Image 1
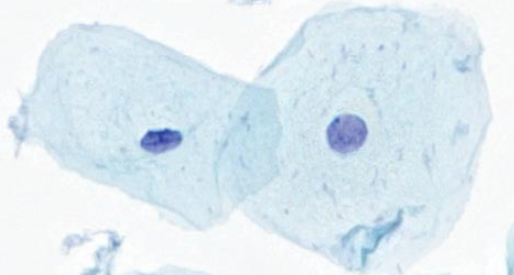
Cervical cytology, Papanicolaou stain.
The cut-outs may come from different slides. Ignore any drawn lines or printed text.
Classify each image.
Read as intermediate squamous cell(s).
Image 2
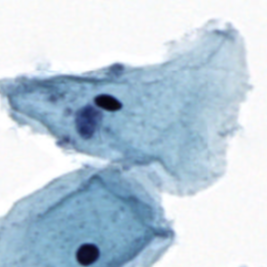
Interpretation: superficial squamous cell(s).
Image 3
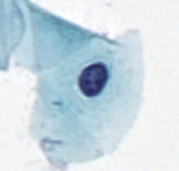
Read as intermediate squamous cell(s).
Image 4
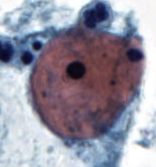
This shows superficial squamous cell(s).
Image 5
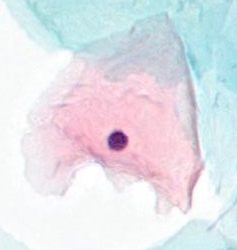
Seen here: superficial squamous cell(s) (category: normal cellular component).
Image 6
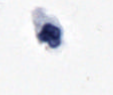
Read as polymorphonuclear neutrophil(s).
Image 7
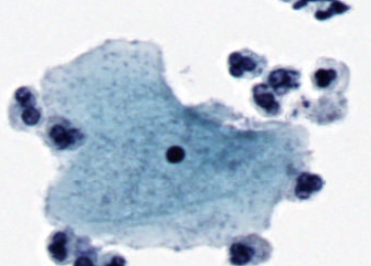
Superficial squamous cell(s).
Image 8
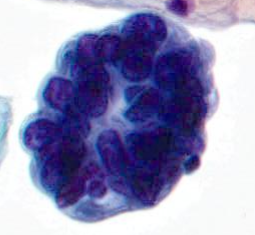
Read as atypical glandular cells, favor neoplastic (AGC-FN).